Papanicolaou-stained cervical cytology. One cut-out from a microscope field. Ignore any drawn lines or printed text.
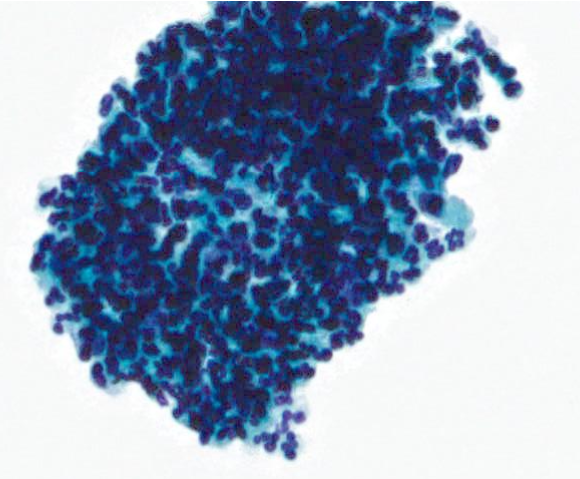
{"finding": "neutrophil(s)"}